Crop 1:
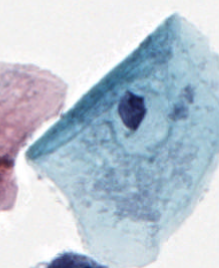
Cervical Pap test under the microscope.
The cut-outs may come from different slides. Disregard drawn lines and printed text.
This shows intermediate squamous cell(s).
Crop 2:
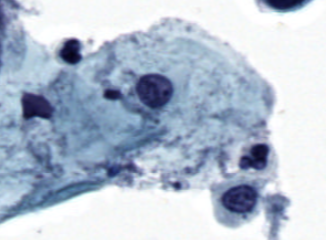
The finding here is intermediate squamous cell(s).
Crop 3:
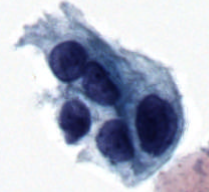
Seen here: LSIL (category: epithelial cell abnormality, squamous).
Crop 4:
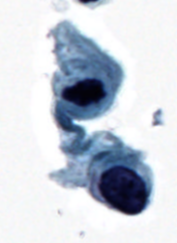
The finding here is high-grade squamous intraepithelial lesion (HSIL).
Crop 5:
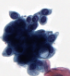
Interpretation: endocervical cell(s).